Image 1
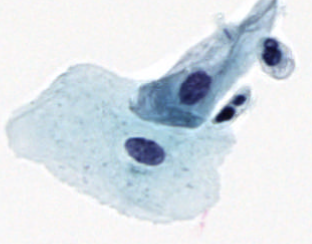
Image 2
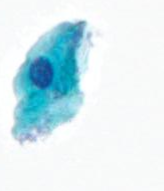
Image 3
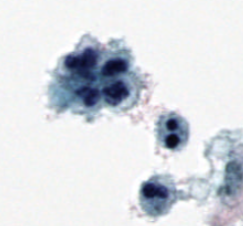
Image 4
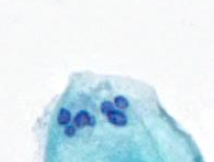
Pap test, light microscopy.
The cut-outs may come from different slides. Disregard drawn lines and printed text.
Image 1: intermediate squamous cell(s)
Image 2: intermediate squamous cell(s)
Image 3: neutrophil(s)
Image 4: neutrophil(s)